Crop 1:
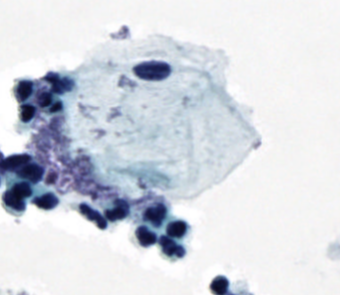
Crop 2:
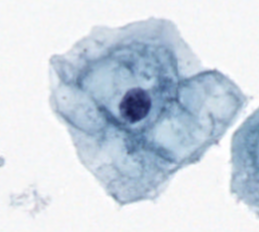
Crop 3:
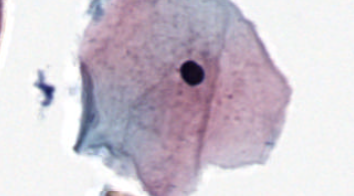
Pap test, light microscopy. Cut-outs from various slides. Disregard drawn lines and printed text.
Crop 1: intermediate squamous cell(s)
Crop 2: intermediate squamous cell(s)
Crop 3: superficial squamous cell(s)